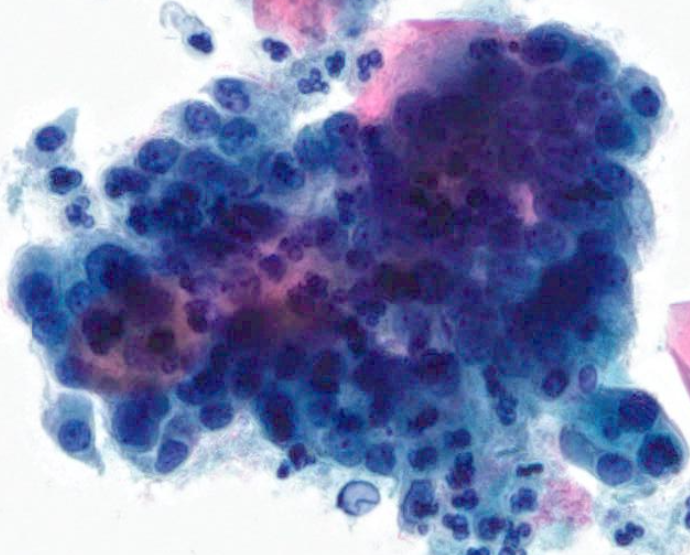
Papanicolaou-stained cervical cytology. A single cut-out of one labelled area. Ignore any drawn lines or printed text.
Interpretation: endocervical cell(s).